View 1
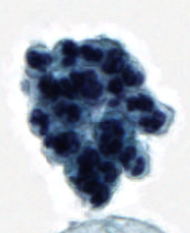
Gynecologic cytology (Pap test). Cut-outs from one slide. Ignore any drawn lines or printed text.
Finding: polymorphonuclear neutrophil(s)
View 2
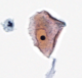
Finding: superficial squamous cell(s)
Category: normal cellular component
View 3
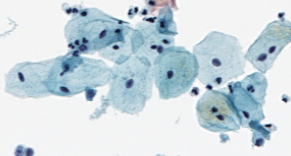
Finding: intermediate squamous cell(s)
Category: normal cellular component
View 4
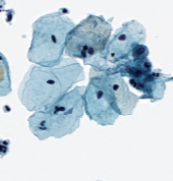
Finding: intermediate squamous cell(s)
Category: normal cellular component
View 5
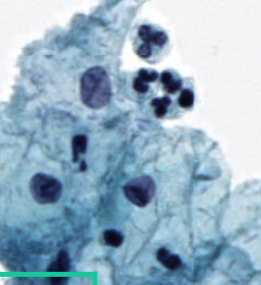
Finding: intermediate squamous cell(s)
Category: normal cellular component